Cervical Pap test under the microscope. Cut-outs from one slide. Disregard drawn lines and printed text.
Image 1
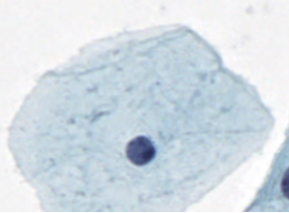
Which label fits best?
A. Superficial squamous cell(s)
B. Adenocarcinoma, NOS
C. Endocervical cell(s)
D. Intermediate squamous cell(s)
A. Superficial squamous cell(s)
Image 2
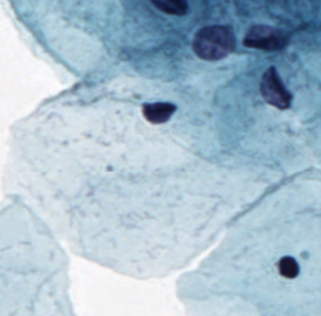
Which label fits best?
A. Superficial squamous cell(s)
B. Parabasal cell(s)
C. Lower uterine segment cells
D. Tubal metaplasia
A. Superficial squamous cell(s)